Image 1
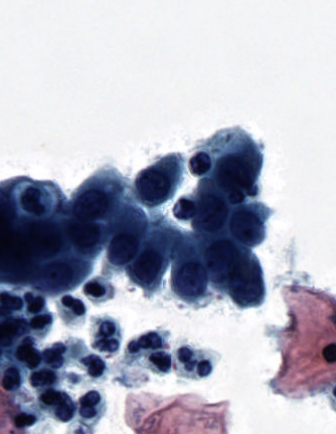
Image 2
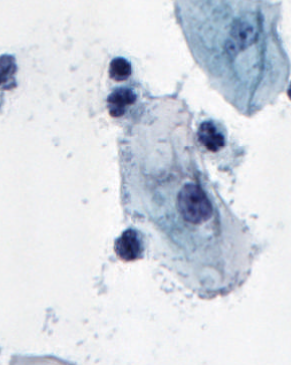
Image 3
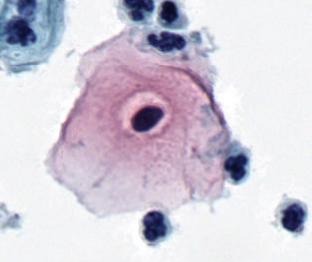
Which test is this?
Papanicolaou-stained cervical cytology.
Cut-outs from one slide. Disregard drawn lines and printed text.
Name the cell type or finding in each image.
Image 1: endocervical cell(s)
Image 2: intermediate squamous cell(s)
Image 3: squamous cell(s) with a perinuclear halo